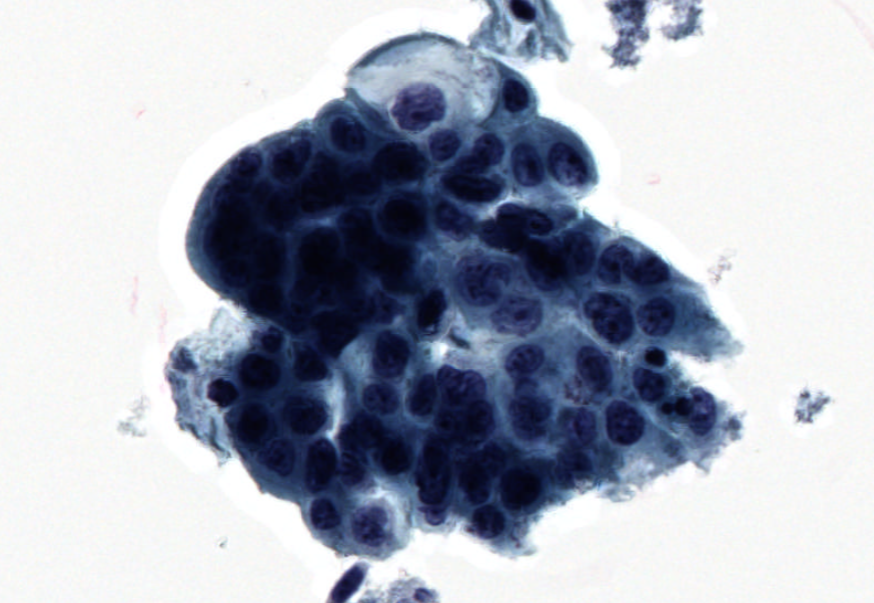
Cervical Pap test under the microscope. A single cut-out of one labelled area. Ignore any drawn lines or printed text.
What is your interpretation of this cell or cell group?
Interpretation: atypical glandular cells, NOS.